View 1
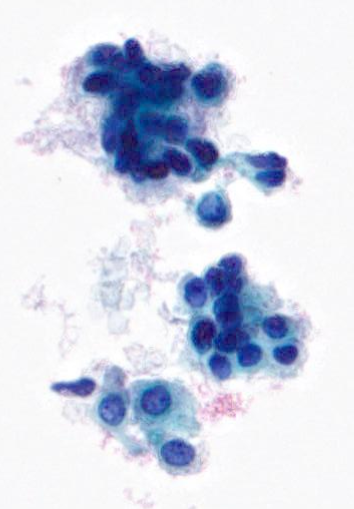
Pap test, light microscopy.
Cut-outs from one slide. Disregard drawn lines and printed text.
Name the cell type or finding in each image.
HSIL.
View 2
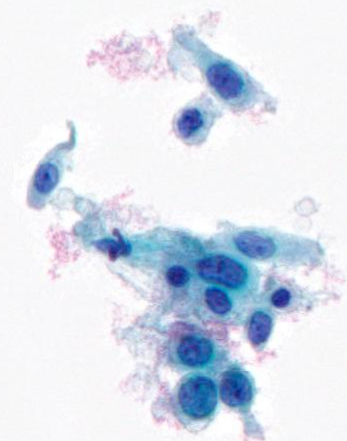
Interpretation: HSIL.
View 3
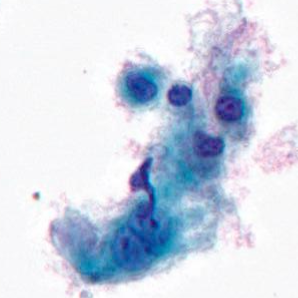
Seen here: HSIL (category: epithelial cell abnormality, squamous).
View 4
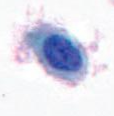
The finding here is HSIL.
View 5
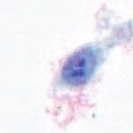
This shows HSIL.